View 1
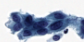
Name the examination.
Gynecologic cytology (Pap test).
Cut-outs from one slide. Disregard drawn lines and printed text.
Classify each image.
The finding here is HSIL.
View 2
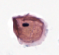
Read as superficial squamous cell(s).
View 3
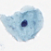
Seen here: intermediate squamous cell(s) (category: normal cellular component).